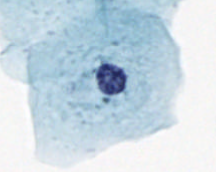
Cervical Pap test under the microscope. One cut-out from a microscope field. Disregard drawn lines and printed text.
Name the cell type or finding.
Intermediate squamous cell(s). Category: normal cellular component.